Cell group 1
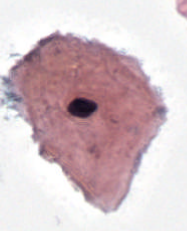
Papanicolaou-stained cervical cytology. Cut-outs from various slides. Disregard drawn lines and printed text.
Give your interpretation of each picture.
This shows superficial squamous cell(s).
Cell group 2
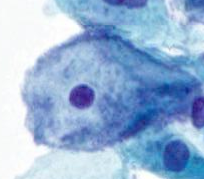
The finding here is Gardnerella vaginalis.
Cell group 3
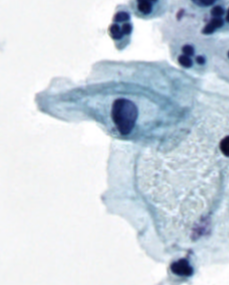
The finding here is intermediate squamous cell(s).
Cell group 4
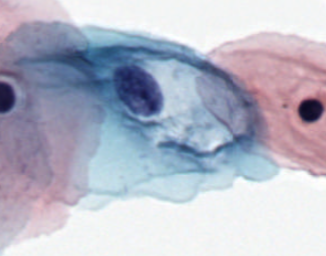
Low-grade squamous intraepithelial lesion (LSIL).